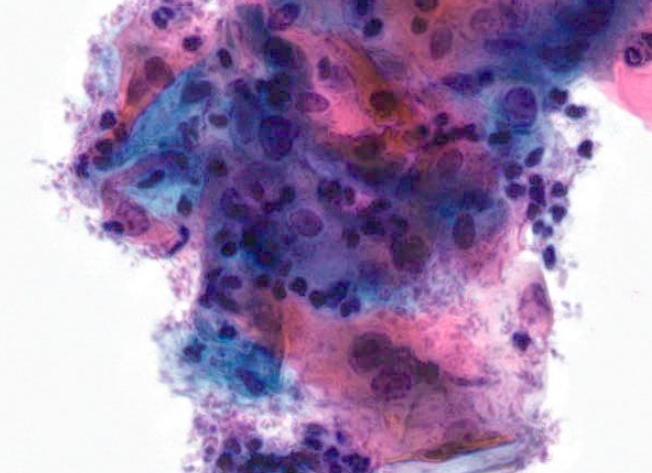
Gynecologic cytology (Pap test).
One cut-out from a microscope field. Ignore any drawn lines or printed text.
Seen here: keratotic change (category: non-neoplastic finding).